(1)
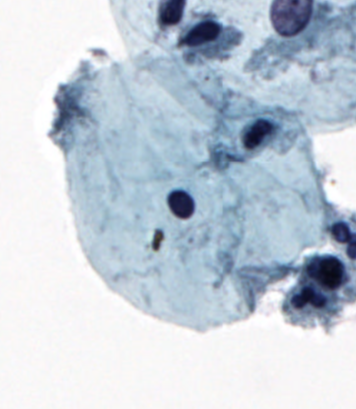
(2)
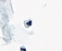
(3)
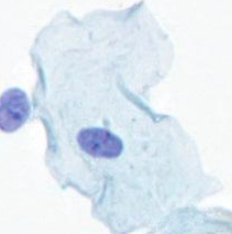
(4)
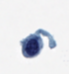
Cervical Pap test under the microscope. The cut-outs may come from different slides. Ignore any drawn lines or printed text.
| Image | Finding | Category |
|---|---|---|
| 1 | superficial squamous cell(s) | normal cellular component |
| 2 | neutrophil(s) | - |
| 3 | intermediate squamous cell(s) | normal cellular component |
| 4 | atypical squamous cells, cannot exclude HSIL (ASC-H) | epithelial cell abnormality, squamous |